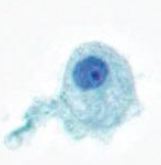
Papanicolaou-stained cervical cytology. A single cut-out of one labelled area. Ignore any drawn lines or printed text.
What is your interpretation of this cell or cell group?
Squamous metaplasia.